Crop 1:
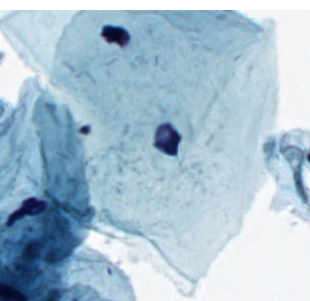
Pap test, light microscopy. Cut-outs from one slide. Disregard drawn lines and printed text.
The finding here is intermediate squamous cell(s).
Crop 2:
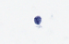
This shows lymphocyte(s).
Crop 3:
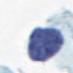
This shows lymphocyte(s).
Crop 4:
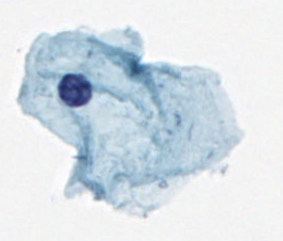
Intermediate squamous cell(s). Category: normal cellular component.
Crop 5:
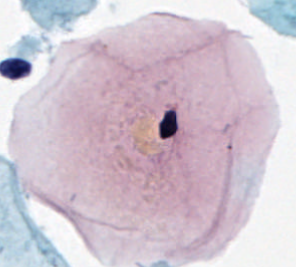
Read as superficial squamous cell(s).
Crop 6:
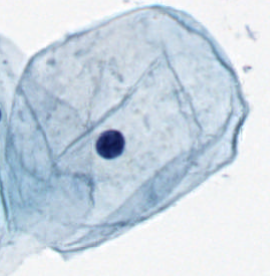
Interpretation: superficial squamous cell(s).
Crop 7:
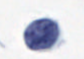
Interpretation: lymphocyte(s).
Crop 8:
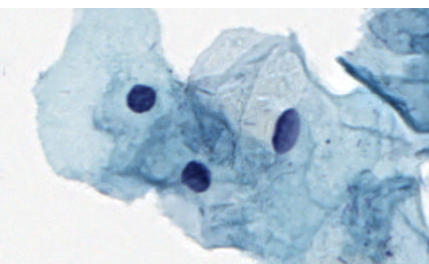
Seen here: intermediate squamous cell(s) (category: normal cellular component).